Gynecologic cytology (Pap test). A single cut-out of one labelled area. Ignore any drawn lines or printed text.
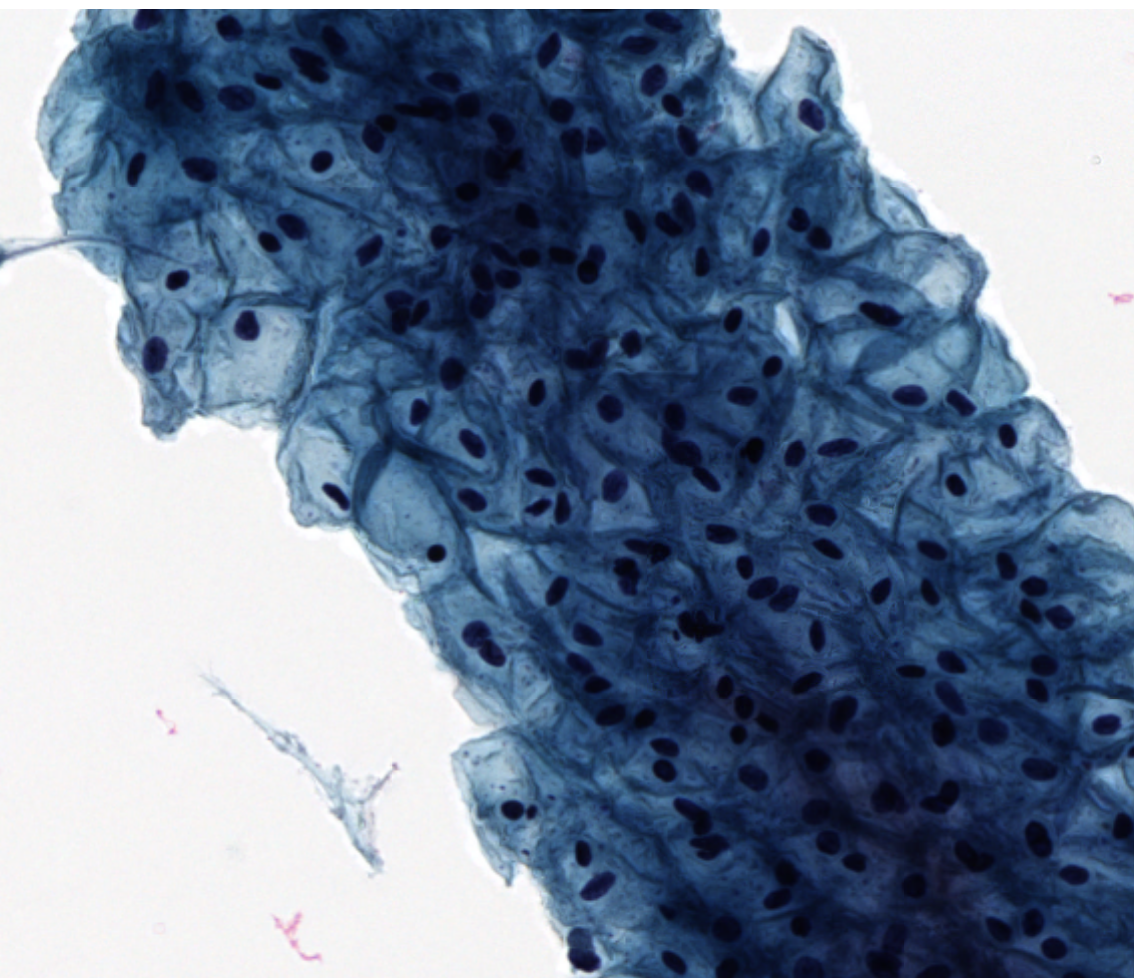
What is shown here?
Interpretation: intermediate squamous cell(s).